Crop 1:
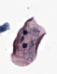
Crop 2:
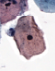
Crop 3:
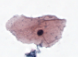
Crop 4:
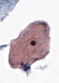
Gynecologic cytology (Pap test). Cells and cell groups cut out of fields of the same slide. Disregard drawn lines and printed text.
Crop 1: superficial squamous cell(s)
Crop 2: superficial squamous cell(s)
Crop 3: superficial squamous cell(s)
Crop 4: superficial squamous cell(s)